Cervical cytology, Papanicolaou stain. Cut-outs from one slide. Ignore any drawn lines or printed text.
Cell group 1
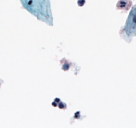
{"finding": "Trichomonas vaginalis", "category": "organism"}
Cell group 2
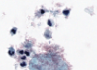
{"finding": "Trichomonas vaginalis", "category": "organism"}
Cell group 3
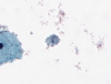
{"finding": "Candida spp.", "category": "organism"}
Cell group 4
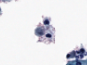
{"finding": "Trichomonas vaginalis", "category": "organism"}
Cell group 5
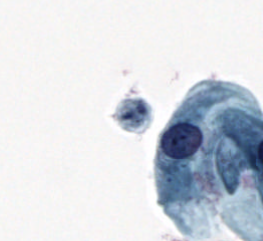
{"finding": "Trichomonas vaginalis", "category": "organism"}
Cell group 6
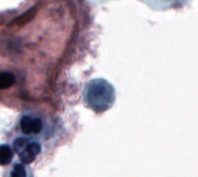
{"finding": "Trichomonas vaginalis", "category": "organism"}